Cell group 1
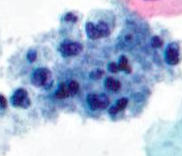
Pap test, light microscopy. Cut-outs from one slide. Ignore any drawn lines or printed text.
Interpretation: polymorphonuclear neutrophil(s).
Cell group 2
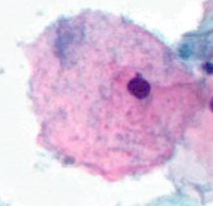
Superficial squamous cell(s). Category: normal cellular component.
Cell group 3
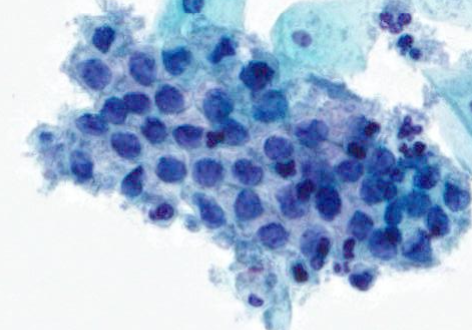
The finding here is endocervical glandular cell(s).
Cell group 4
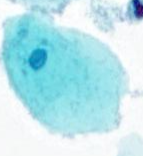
Interpretation: intermediate squamous cell(s).
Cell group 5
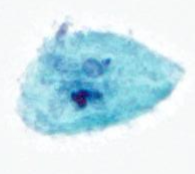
Shift in flora suggestive of bacterial vaginosis.
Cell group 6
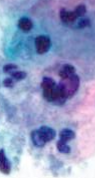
This shows polymorphonuclear neutrophil(s).
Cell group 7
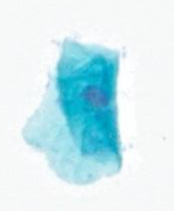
This shows intermediate squamous cell(s).
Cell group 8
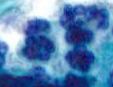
Polymorphonuclear neutrophil(s).